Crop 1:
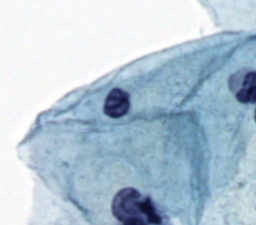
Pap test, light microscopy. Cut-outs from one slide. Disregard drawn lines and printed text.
Read as intermediate squamous cell(s).
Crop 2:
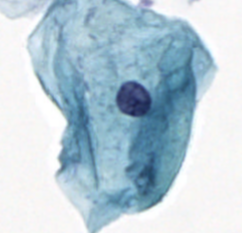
Seen here: intermediate squamous cell(s) (category: normal cellular component).
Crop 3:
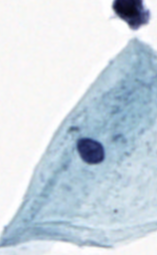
Seen here: intermediate squamous cell(s) (category: normal cellular component).
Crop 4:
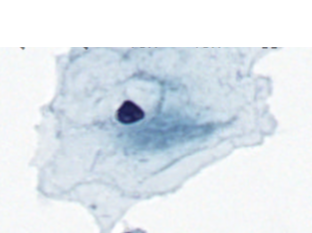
Interpretation: intermediate squamous cell(s).
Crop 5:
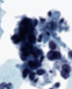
High-grade squamous intraepithelial lesion (HSIL).
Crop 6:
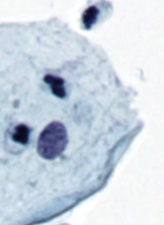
Seen here: intermediate squamous cell(s) (category: normal cellular component).
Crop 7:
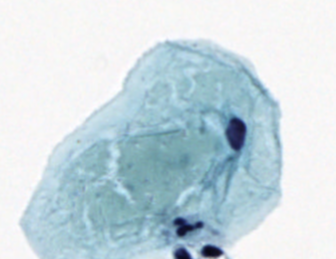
This shows superficial squamous cell(s).
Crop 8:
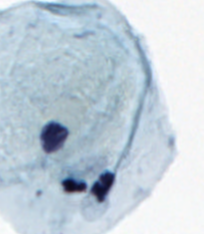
Interpretation: intermediate squamous cell(s).